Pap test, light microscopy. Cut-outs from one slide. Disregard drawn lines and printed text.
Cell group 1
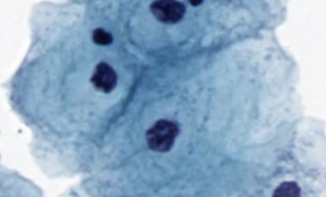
Interpretation: intermediate squamous cell(s).
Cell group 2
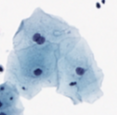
Read as intermediate squamous cell(s).
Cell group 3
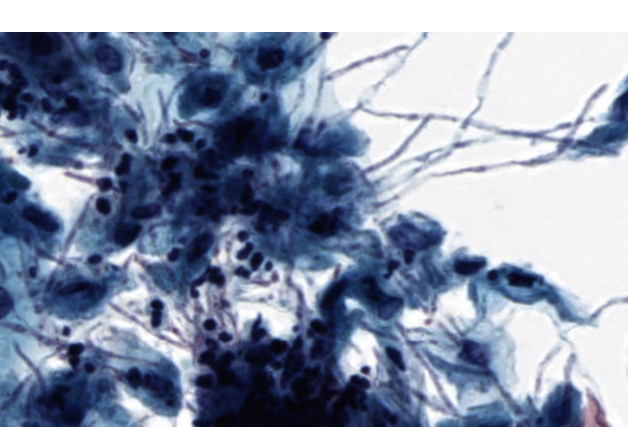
Fungal organisms morphologically consistent with Candida spp.
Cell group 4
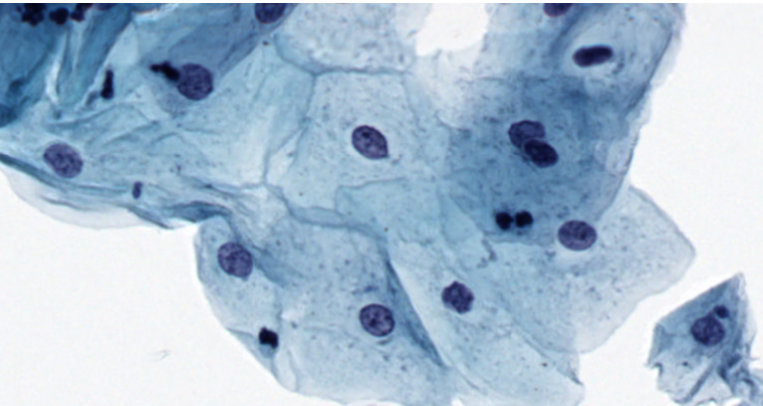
Read as intermediate squamous cell(s).
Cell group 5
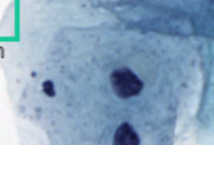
Interpretation: intermediate squamous cell(s).